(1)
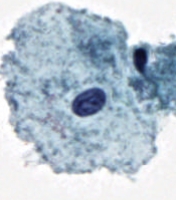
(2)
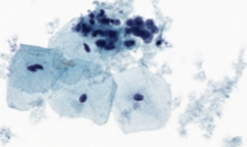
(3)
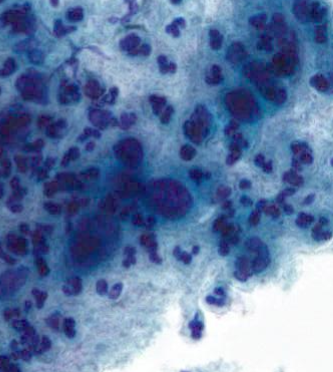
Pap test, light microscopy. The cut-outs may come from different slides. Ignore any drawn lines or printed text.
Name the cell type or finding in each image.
Image 1: intermediate squamous cell(s)
Image 2: superficial squamous cell(s)
Image 3: HSIL